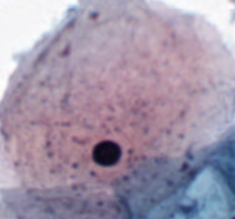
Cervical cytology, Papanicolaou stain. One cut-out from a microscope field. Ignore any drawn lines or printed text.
Finding: superficial squamous cell(s)
Category: normal cellular component